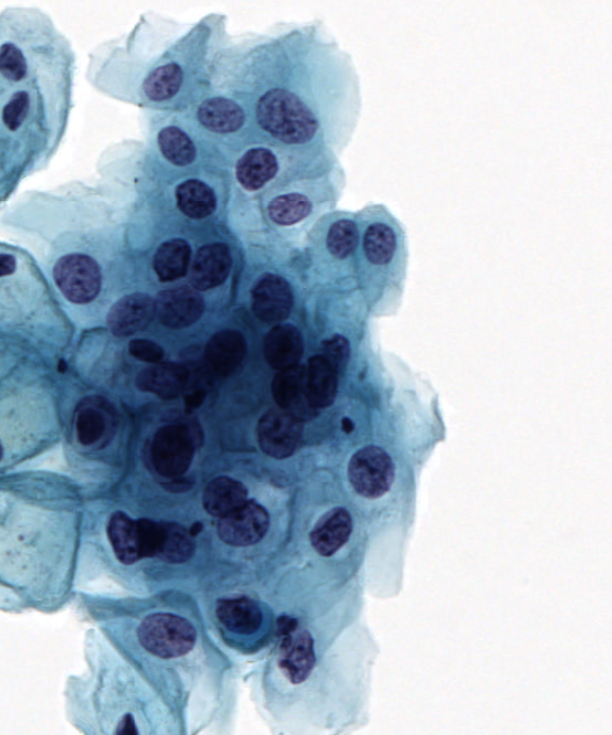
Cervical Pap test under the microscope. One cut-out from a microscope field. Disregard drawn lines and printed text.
This shows LSIL.